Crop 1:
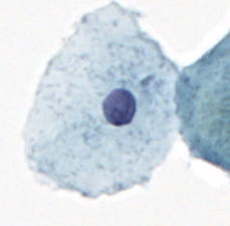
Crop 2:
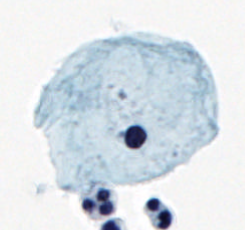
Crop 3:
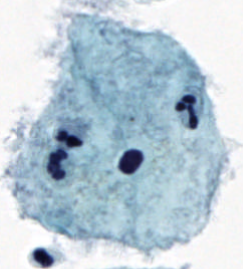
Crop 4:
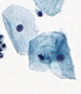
Cervical cytology, Papanicolaou stain.
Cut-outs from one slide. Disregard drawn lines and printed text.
{"crop_1": "intermediate squamous cell(s)", "crop_2": "superficial squamous cell(s)", "crop_3": "superficial squamous cell(s)", "crop_4": "intermediate squamous cell(s)"}